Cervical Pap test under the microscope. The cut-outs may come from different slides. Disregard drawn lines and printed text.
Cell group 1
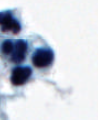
Neutrophil(s).
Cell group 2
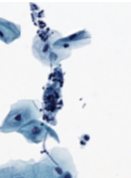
Interpretation: Candida spp.
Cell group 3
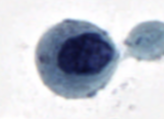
Seen here: ASC-H (category: epithelial cell abnormality, squamous).
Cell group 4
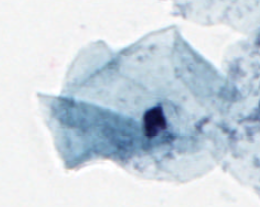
The finding here is superficial squamous cell(s).
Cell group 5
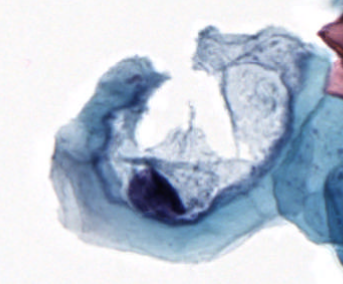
The finding here is LSIL.